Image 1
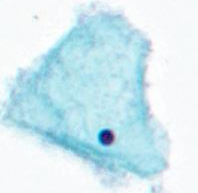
Gynecologic cytology (Pap test).
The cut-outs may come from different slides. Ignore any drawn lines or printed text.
Read as superficial squamous cell(s).
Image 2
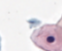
This shows Trichomonas vaginalis.
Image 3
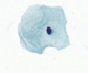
The finding here is superficial squamous cell(s).